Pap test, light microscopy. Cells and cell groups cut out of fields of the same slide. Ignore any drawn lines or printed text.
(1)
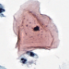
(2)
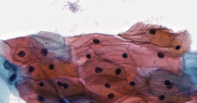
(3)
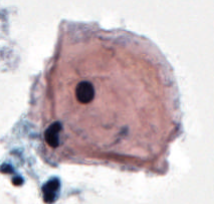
Image 1: superficial squamous cell(s)
Image 2: superficial squamous cell(s)
Image 3: superficial squamous cell(s)